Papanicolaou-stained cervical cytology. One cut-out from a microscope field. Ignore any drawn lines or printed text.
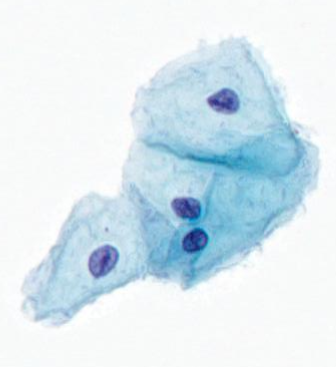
{"finding": "intermediate squamous cell(s)", "category": "normal cellular component"}